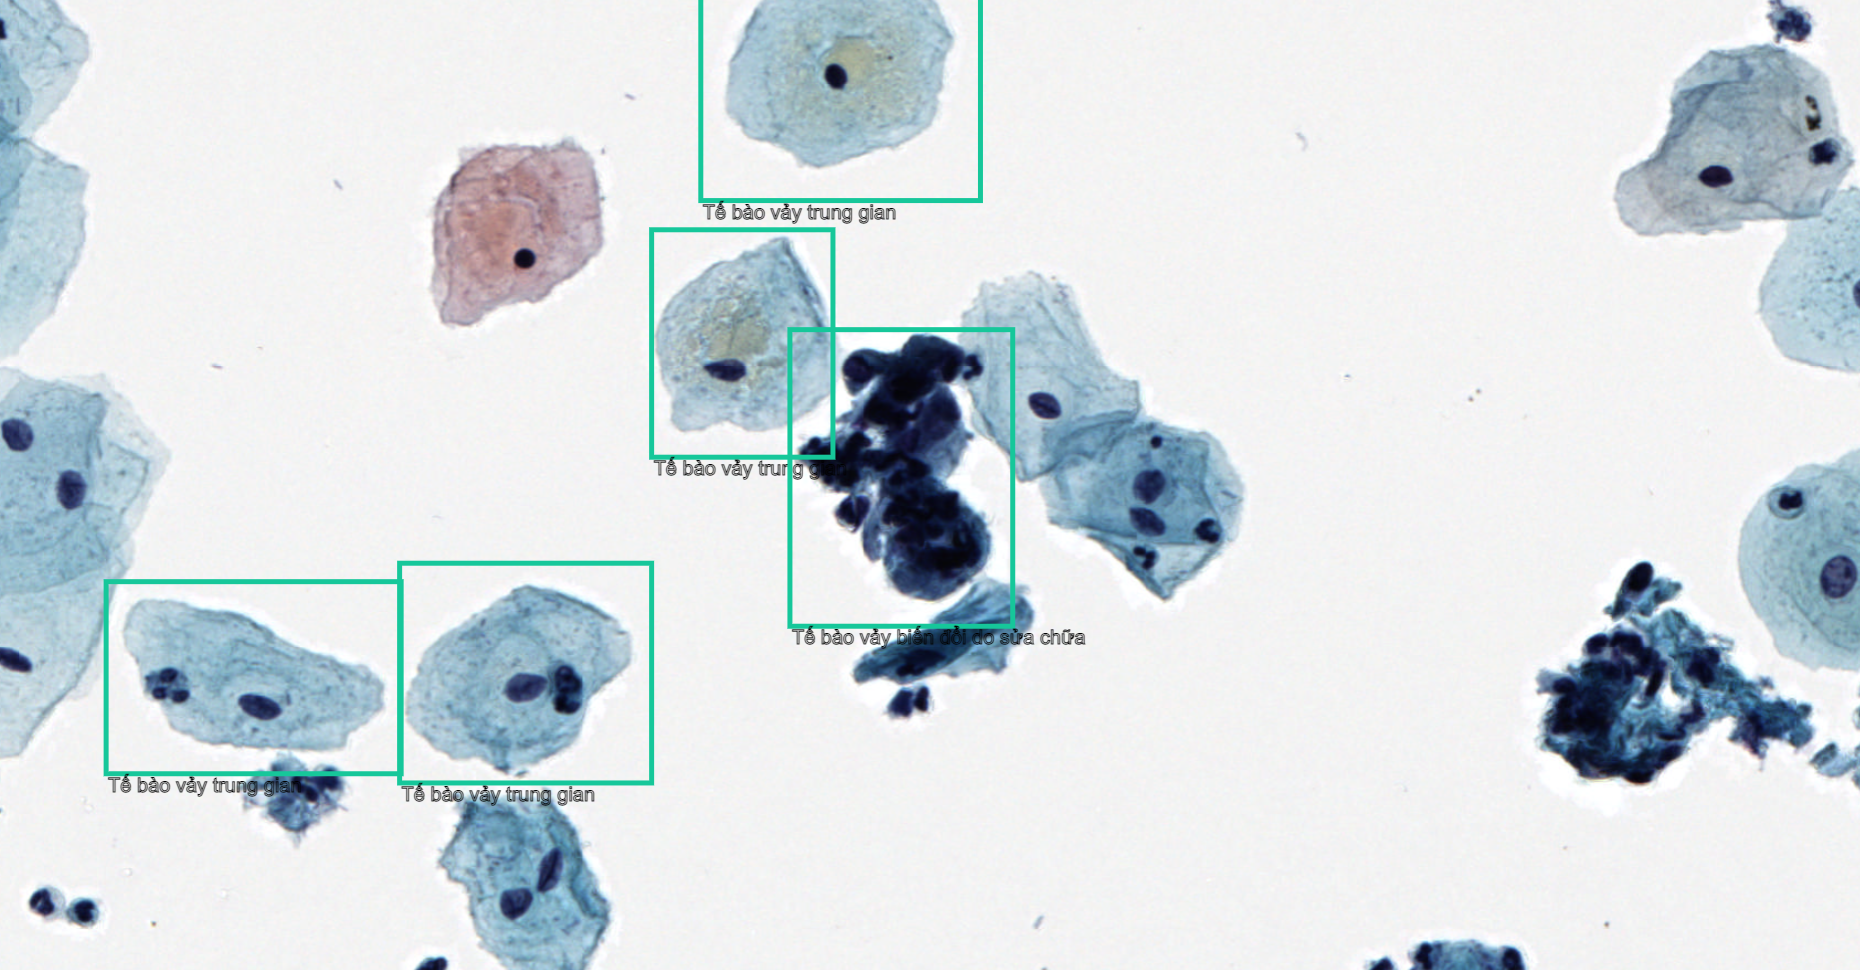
Papanicolaou-stained cervical cytology.
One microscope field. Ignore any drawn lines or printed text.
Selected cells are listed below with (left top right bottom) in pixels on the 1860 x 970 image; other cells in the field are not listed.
1. Intermediate squamous cell(s): (106 582 401 774)
2. Intermediate squamous cell(s): (400 563 652 783)
3. Superficial squamous cell(s): (415 128 638 342)
4. Intermediate squamous cell(s): (652 230 833 457)
5. Intermediate squamous cell(s): (701 0 980 201)
6. Intermediate squamous cell(s): (951 262 1272 632)
7. Intermediate squamous cell(s): (1615 35 1835 253)
8. Intermediate squamous cell(s): (1729 391 1860 694)